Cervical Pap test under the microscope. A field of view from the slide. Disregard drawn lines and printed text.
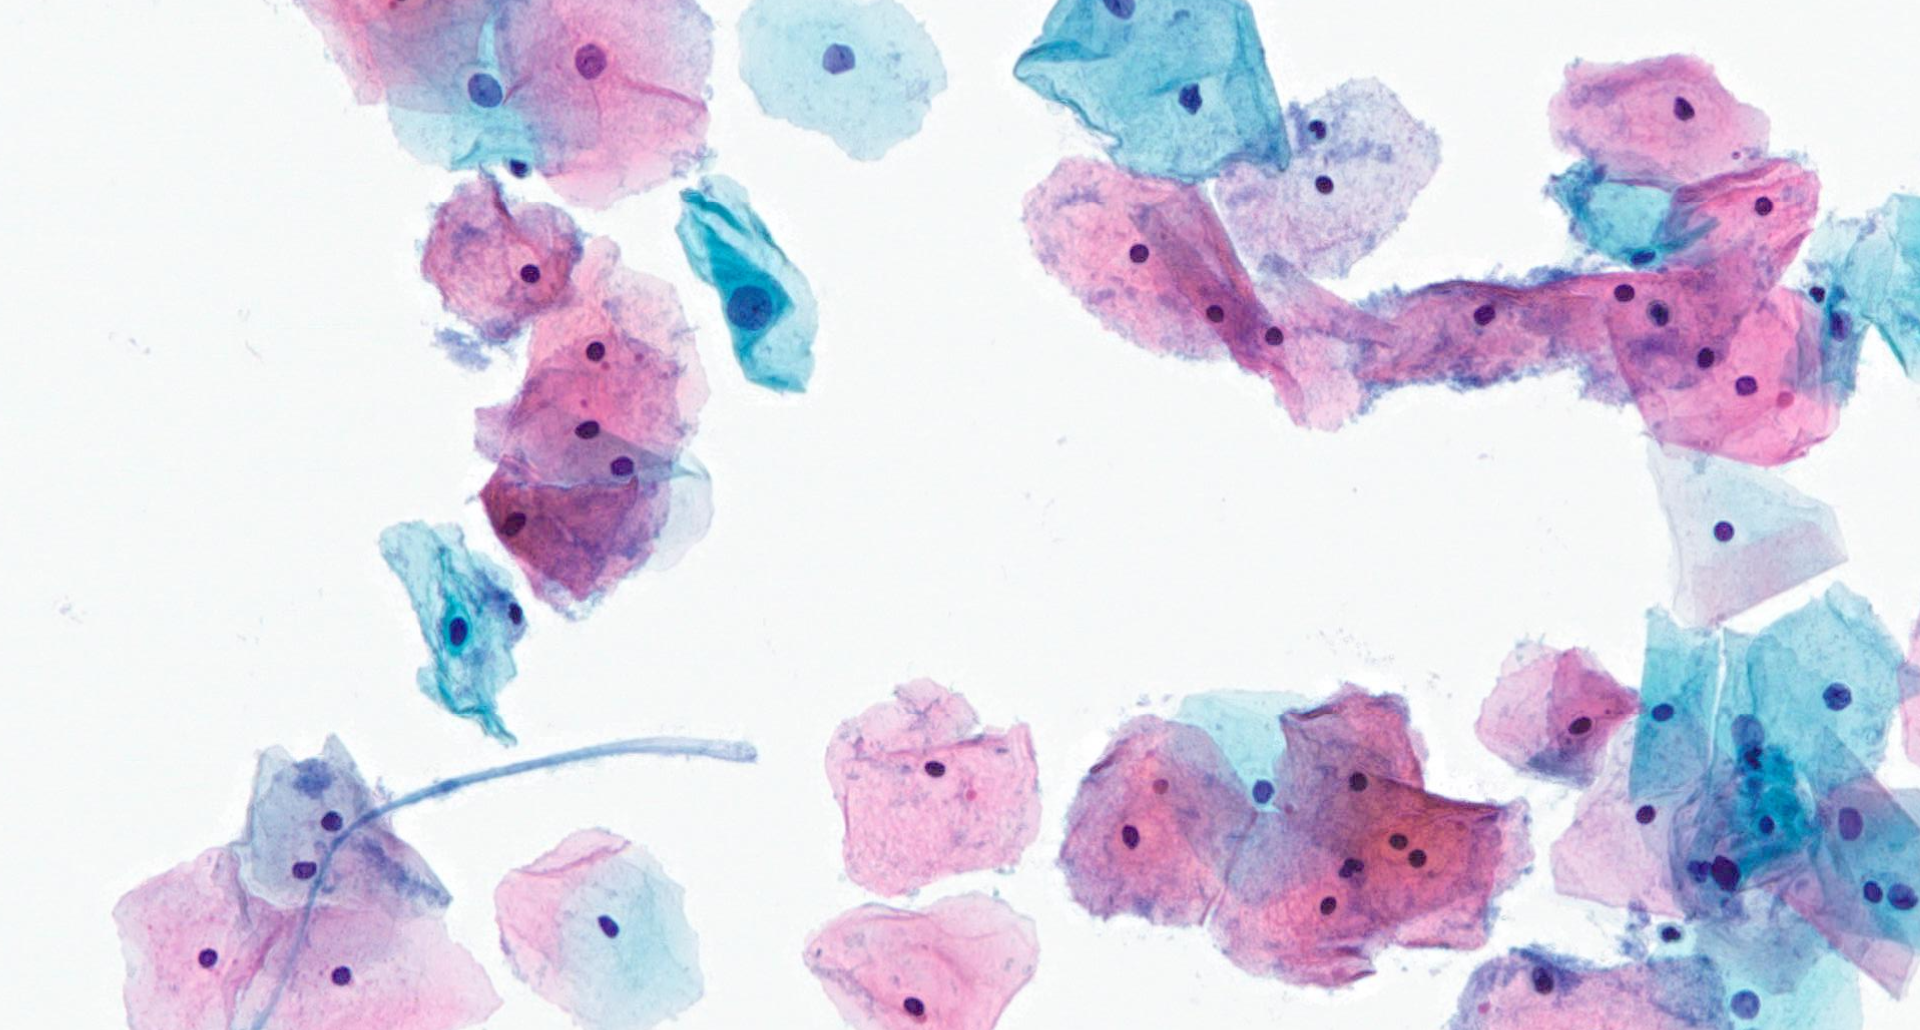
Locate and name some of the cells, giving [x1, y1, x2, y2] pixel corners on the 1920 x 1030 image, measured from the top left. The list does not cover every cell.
1. Superficial squamous cell(s): [311, 151, 735, 746]
2. Intermediate squamous cell(s): [665, 162, 866, 451]
3. Intermediate squamous cell(s): [731, 2, 963, 189]
4. Superficial squamous cell(s): [787, 645, 1536, 1030]
5. Superficial squamous cell(s): [1002, 2, 1918, 622]